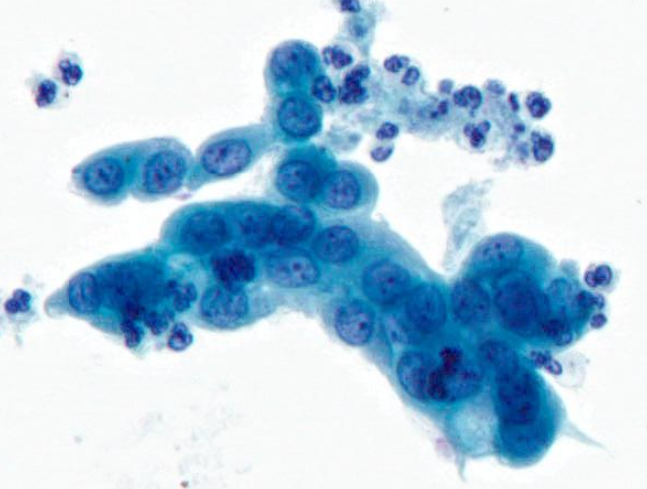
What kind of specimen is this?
Cervical Pap test under the microscope.
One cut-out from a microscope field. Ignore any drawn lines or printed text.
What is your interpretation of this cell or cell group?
The finding here is squamous metaplasia.